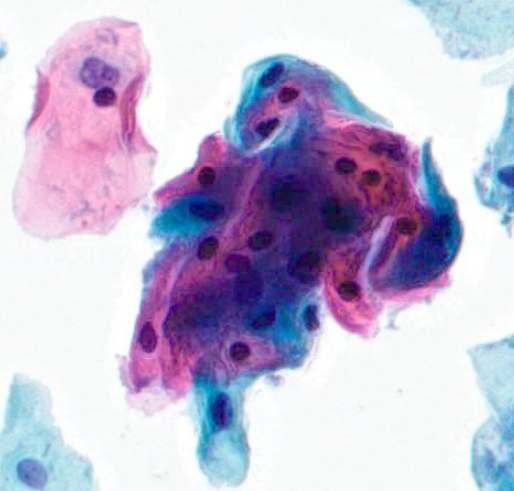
Cervical cytology, Papanicolaou stain.
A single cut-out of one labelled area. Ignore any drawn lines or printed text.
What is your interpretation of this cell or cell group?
Superficial squamous cell(s).